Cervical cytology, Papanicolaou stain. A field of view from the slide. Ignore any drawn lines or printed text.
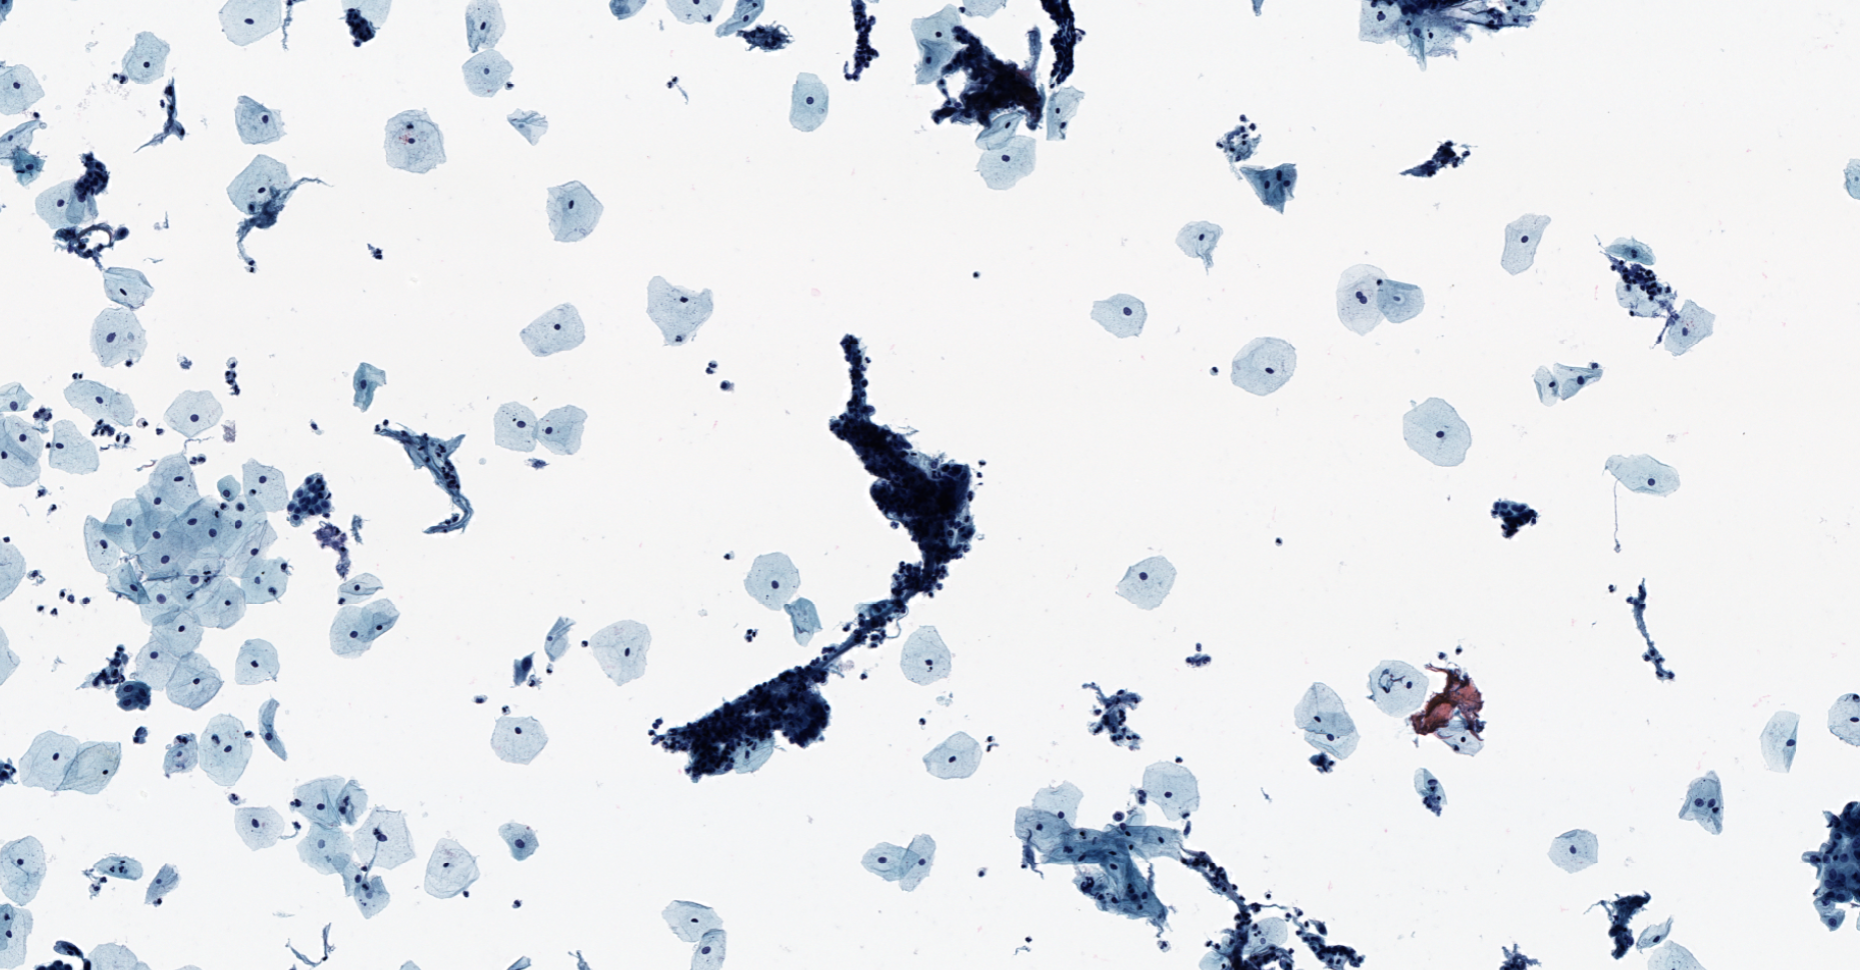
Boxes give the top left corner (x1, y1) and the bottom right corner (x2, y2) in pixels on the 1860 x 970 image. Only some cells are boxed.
Neutrophil(s) at x1=96, y1=421, x2=150, y2=459
Neutrophil(s) at x1=216, y1=347, x2=266, y2=405
Squamous metaplasia at x1=282, y1=468, x2=340, y2=531
Neutrophil(s) at x1=356, y1=223, x2=406, y2=276
Squamous metaplasia at x1=501, y1=641, x2=561, y2=695
Neutrophil(s) at x1=701, y1=355, x2=751, y2=405
Neutrophil(s) at x1=1175, y1=635, x2=1233, y2=675
Neutrophil(s) at x1=1404, y1=126, x2=1484, y2=185
Squamous metaplasia at x1=1471, y1=495, x2=1563, y2=556
Neutrophil(s) at x1=1595, y1=562, x2=1699, y2=710